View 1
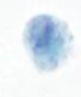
Cervical Pap test under the microscope.
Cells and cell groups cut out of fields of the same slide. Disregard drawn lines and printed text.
Seen here: Trichomonas vaginalis (category: organism).
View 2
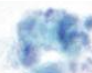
Read as Trichomonas vaginalis.
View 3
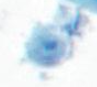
The finding here is Trichomonas vaginalis.
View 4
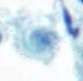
Trichomonas vaginalis. Category: organism.
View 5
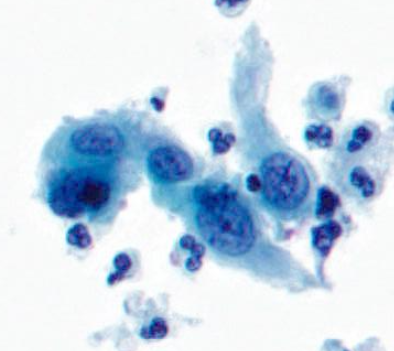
Squamous metaplasia.
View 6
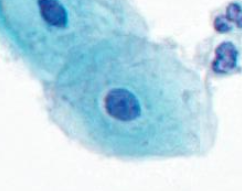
This shows intermediate squamous cell(s).
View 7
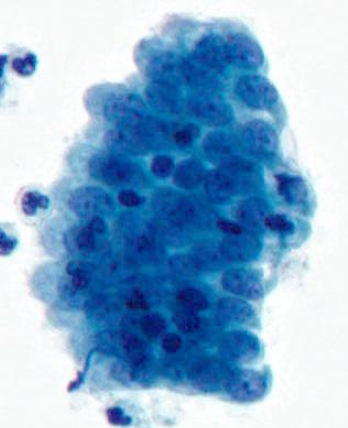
Seen here: endocervical glandular cell(s) (category: normal cellular component).
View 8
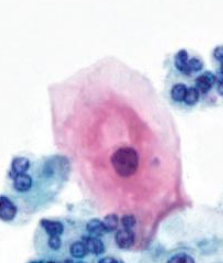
The finding here is superficial squamous cell(s).